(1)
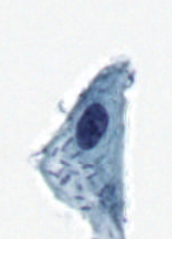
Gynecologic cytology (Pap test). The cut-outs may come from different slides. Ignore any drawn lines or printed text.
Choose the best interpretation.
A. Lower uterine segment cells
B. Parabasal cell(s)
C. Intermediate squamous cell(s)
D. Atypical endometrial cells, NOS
C. Intermediate squamous cell(s)
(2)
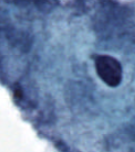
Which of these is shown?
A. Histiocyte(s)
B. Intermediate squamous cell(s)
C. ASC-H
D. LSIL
B. Intermediate squamous cell(s)
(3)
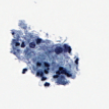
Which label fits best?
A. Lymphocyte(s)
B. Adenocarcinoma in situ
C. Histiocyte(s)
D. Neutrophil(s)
D. Neutrophil(s)